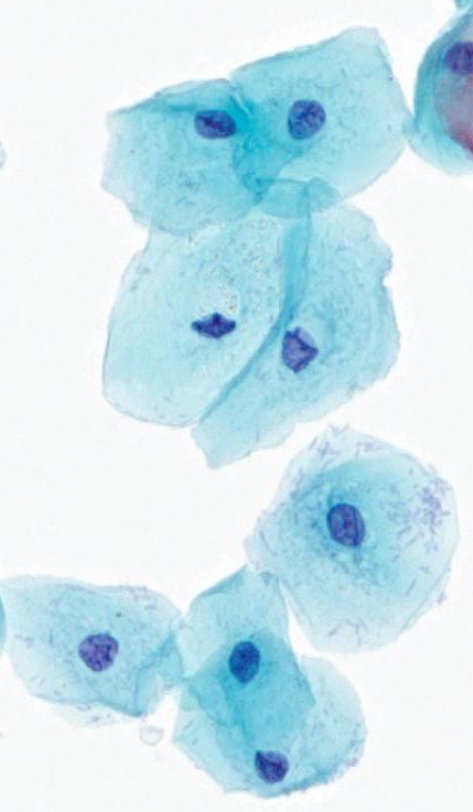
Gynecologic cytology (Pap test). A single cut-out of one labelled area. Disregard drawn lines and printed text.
{"finding": "intermediate squamous cell(s)", "category": "normal cellular component"}